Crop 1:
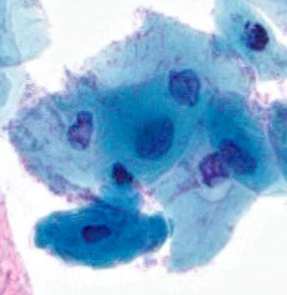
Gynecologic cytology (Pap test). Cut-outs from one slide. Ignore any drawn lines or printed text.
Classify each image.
Read as squamous metaplasia.
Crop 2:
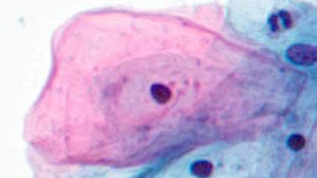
Seen here: superficial squamous cell(s) (category: normal cellular component).
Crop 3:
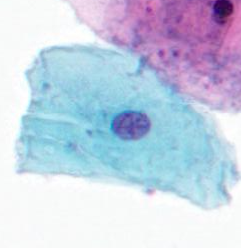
This shows intermediate squamous cell(s).